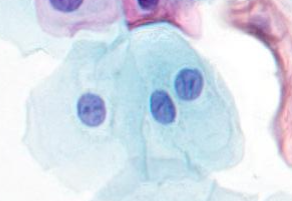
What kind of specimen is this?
Cervical Pap test under the microscope.
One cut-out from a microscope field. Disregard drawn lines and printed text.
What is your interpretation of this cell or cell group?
This shows intermediate squamous cell(s).